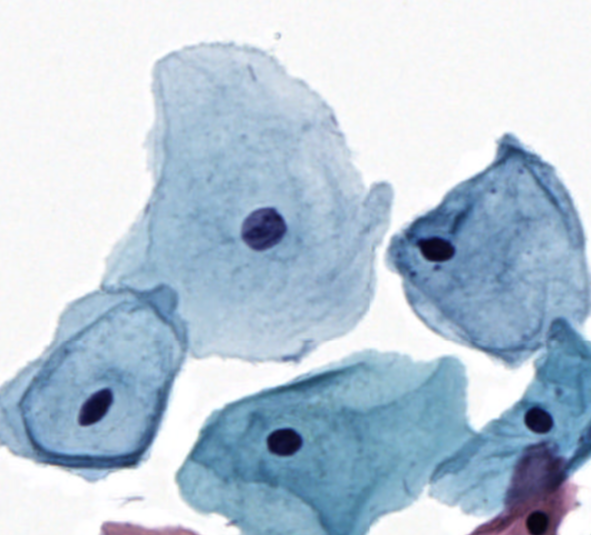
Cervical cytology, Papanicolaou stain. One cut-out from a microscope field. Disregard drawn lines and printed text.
Intermediate squamous cell(s). Category: normal cellular component.